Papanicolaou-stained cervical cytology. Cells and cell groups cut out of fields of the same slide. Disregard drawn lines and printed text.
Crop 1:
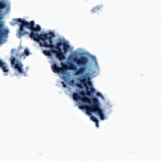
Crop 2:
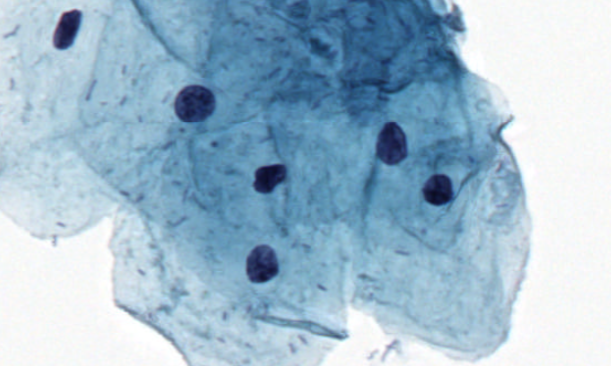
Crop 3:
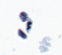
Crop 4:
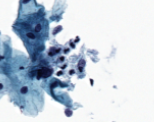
Crop 1: polymorphonuclear neutrophil(s)
Crop 2: intermediate squamous cell(s)
Crop 3: polymorphonuclear neutrophil(s)
Crop 4: polymorphonuclear neutrophil(s)